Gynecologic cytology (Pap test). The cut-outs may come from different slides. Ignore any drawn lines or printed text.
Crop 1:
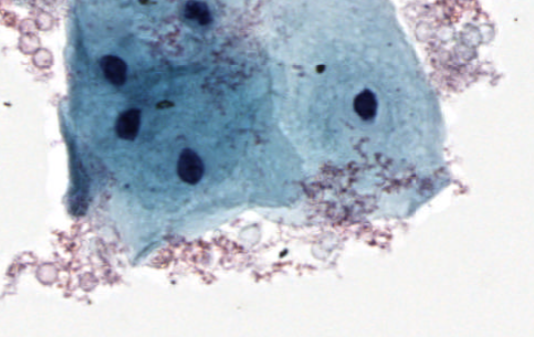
Finding: superficial squamous cell(s)
Category: normal cellular component
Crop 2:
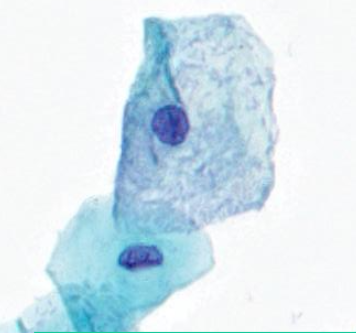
Finding: intermediate squamous cell(s)
Category: normal cellular component
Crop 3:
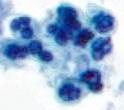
Finding: polymorphonuclear neutrophil(s)
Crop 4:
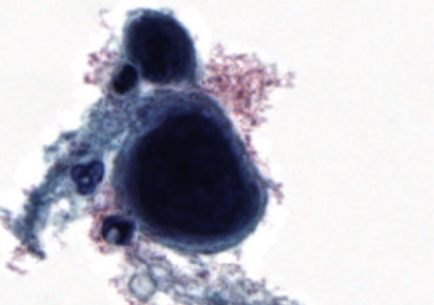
Finding: high-grade squamous intraepithelial lesion (HSIL)
Category: epithelial cell abnormality, squamous
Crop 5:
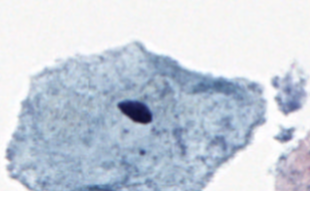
Finding: superficial squamous cell(s)
Category: normal cellular component